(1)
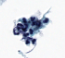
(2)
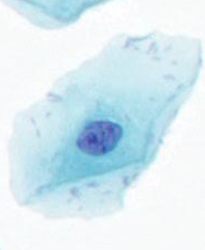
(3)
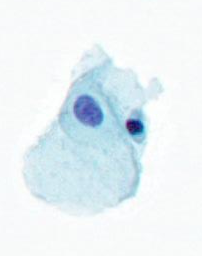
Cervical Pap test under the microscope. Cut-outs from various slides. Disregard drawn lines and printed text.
Image 1: atypical squamous cells, cannot exclude HSIL (ASC-H)
Image 2: intermediate squamous cell(s)
Image 3: intermediate squamous cell(s)